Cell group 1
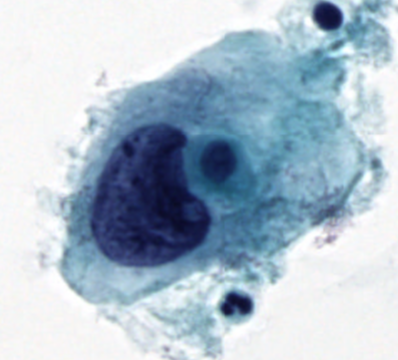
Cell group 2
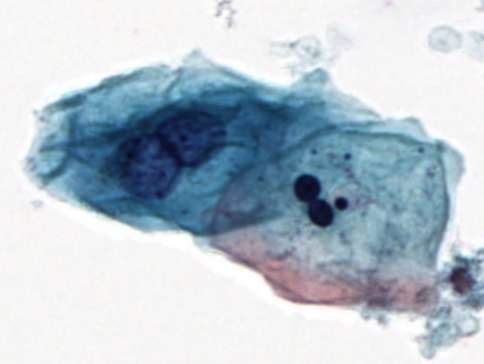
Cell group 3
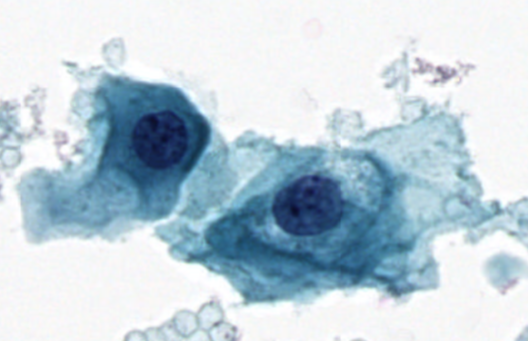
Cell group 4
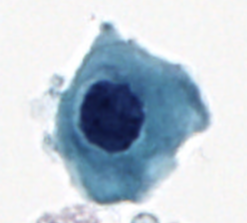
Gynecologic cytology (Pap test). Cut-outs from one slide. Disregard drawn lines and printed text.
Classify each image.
Cell group 1: atypical squamous cells, cannot exclude HSIL (ASC-H)
Cell group 2: ASC-US
Cell group 3: ASC-US
Cell group 4: ASC-US